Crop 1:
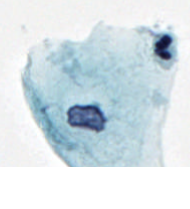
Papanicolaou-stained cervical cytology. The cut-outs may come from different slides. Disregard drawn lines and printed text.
Seen here: intermediate squamous cell(s) (category: normal cellular component).
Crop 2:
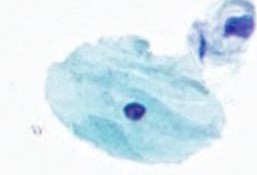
Superficial squamous cell(s).
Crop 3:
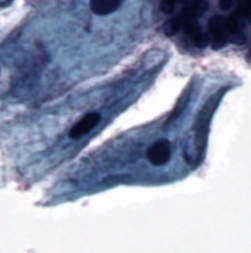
This shows superficial squamous cell(s).
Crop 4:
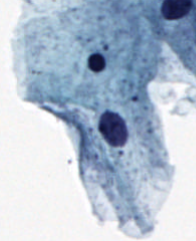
Seen here: intermediate squamous cell(s) (category: normal cellular component).
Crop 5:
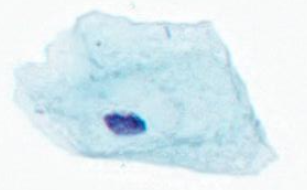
Superficial squamous cell(s). Category: normal cellular component.
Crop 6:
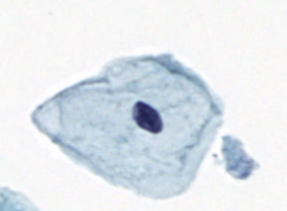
The finding here is intermediate squamous cell(s).
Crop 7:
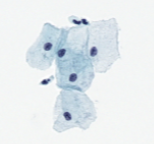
Seen here: intermediate squamous cell(s) (category: normal cellular component).
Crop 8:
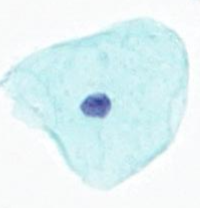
Intermediate squamous cell(s).